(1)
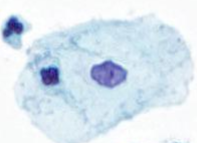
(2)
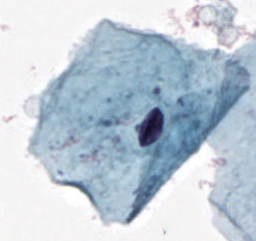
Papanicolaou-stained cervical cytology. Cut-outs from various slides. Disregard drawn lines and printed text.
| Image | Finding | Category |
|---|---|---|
| 1 | intermediate squamous cell(s) | normal cellular component |
| 2 | intermediate squamous cell(s) | normal cellular component |